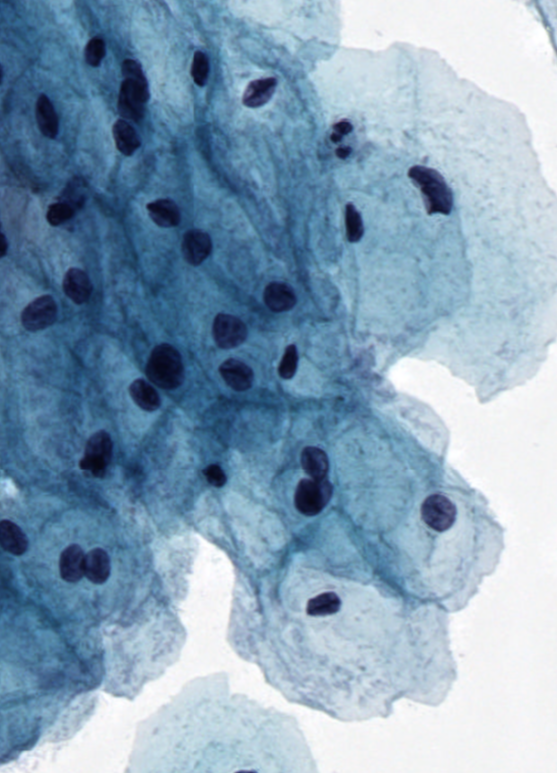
Cervical Pap test under the microscope.
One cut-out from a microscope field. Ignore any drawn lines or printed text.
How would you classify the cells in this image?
The finding here is intermediate squamous cell(s).